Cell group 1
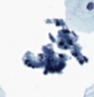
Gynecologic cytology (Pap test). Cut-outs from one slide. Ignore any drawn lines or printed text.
Finding: polymorphonuclear neutrophil(s)
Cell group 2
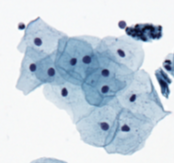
Finding: superficial squamous cell(s)
Category: normal cellular component
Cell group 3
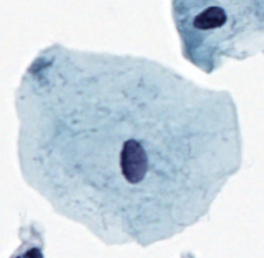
Finding: intermediate squamous cell(s)
Category: normal cellular component